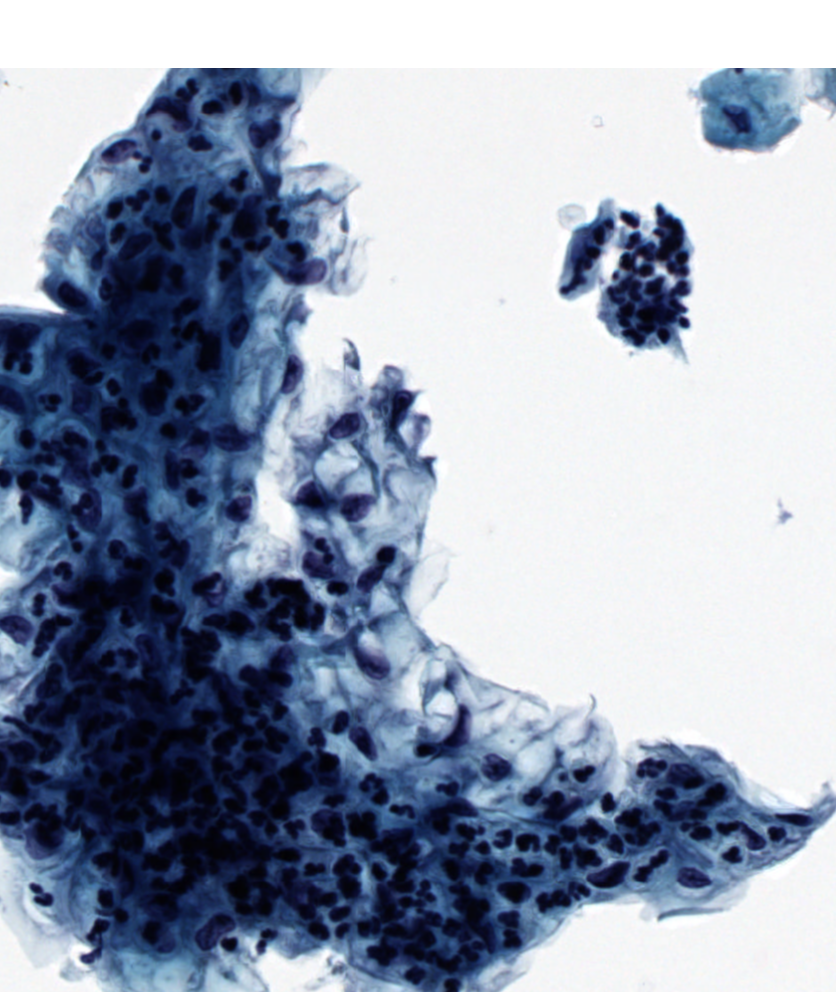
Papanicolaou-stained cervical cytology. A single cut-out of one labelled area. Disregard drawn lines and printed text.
Finding: squamous cell(s) with repair
Category: non-neoplastic finding